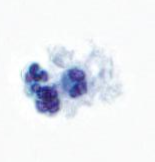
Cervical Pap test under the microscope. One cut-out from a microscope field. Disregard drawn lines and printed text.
Finding: polymorphonuclear neutrophil(s)